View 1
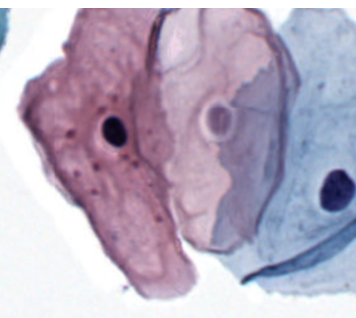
Papanicolaou-stained cervical cytology.
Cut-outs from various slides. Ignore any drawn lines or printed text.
Finding: superficial squamous cell(s)
Category: normal cellular component
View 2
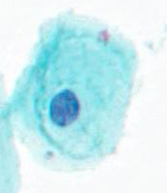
Finding: intermediate squamous cell(s)
Category: normal cellular component
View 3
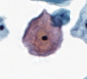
Finding: shift in flora suggestive of bacterial vaginosis
Category: organism
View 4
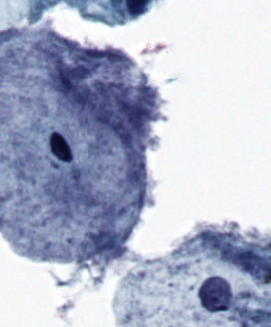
Finding: shift in flora suggestive of bacterial vaginosis
Category: organism